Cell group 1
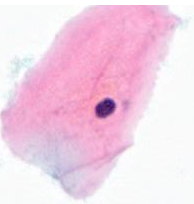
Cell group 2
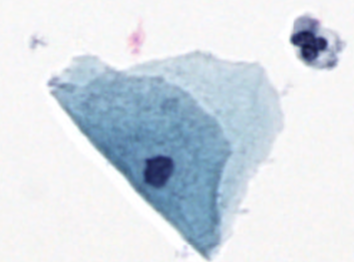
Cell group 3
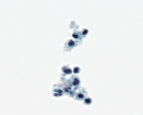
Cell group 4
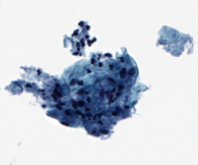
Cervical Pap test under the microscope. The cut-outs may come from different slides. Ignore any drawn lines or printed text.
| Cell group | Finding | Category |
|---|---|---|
| 1 | superficial squamous cell(s) | normal cellular component |
| 2 | intermediate squamous cell(s) | normal cellular component |
| 3 | polymorphonuclear neutrophil(s) | - |
| 4 | polymorphonuclear neutrophil(s) | - |